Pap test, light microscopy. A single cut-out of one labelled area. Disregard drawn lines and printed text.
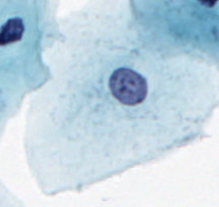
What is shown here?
This shows intermediate squamous cell(s).